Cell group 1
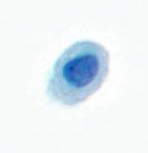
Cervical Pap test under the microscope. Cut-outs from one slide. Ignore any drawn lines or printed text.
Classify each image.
This shows squamous metaplasia.
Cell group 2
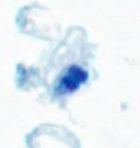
Interpretation: polymorphonuclear neutrophil(s).
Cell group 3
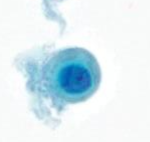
Interpretation: parabasal cell(s).
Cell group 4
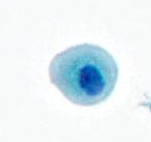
Seen here: parabasal cell(s) (category: normal cellular component).
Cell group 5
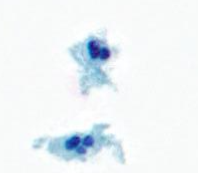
Read as polymorphonuclear neutrophil(s).
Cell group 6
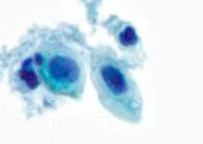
Seen here: squamous metaplasia (category: non-neoplastic finding).